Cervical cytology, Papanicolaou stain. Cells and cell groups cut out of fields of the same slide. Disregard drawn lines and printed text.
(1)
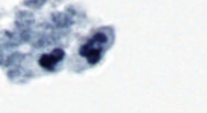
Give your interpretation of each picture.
Neutrophil(s).
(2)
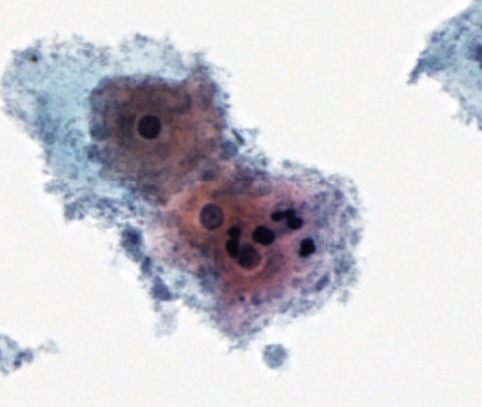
Gardnerella vaginalis.
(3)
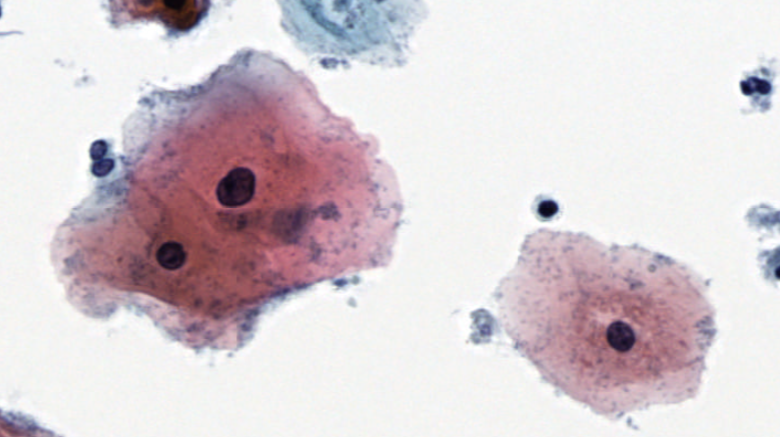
Read as Gardnerella vaginalis.
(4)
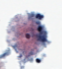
Seen here: Gardnerella vaginalis (category: organism).